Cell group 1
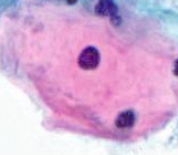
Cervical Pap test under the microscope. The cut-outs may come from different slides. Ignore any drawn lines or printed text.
Interpretation: superficial squamous cell(s).
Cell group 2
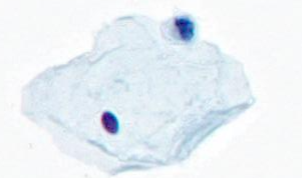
Interpretation: superficial squamous cell(s).
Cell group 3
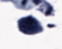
Cell(s) infected with herpes simplex virus (HSV). Category: organism.
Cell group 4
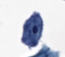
Gardnerella vaginalis. Category: organism.
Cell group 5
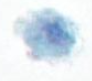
Seen here: Trichomonas vaginalis (category: organism).